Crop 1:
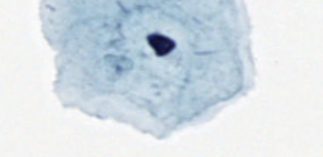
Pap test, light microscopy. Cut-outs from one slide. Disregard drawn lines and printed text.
{"finding": "superficial squamous cell(s)", "category": "normal cellular component"}
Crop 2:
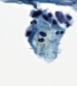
{"finding": "neutrophil(s)"}
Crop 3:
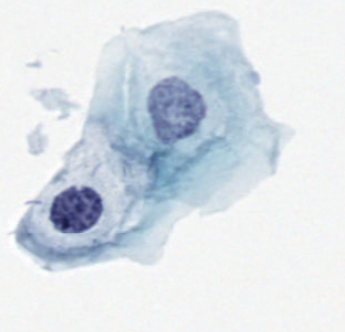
{"finding": "ASC-US", "category": "epithelial cell abnormality, squamous"}
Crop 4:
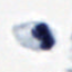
{"finding": "neutrophil(s)"}
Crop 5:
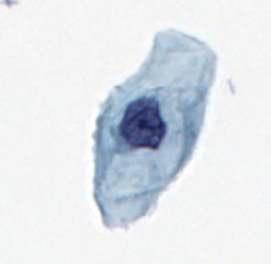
{"finding": "ASC-US", "category": "epithelial cell abnormality, squamous"}
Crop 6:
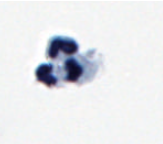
{"finding": "neutrophil(s)"}